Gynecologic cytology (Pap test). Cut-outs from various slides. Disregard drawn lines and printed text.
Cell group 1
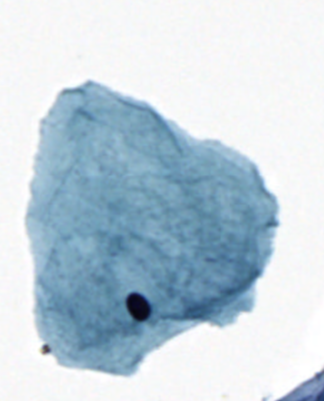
This shows superficial squamous cell(s).
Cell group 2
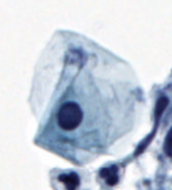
Read as superficial squamous cell(s).
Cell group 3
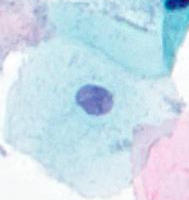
Interpretation: intermediate squamous cell(s).